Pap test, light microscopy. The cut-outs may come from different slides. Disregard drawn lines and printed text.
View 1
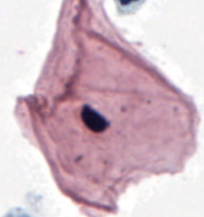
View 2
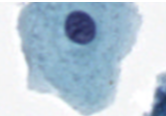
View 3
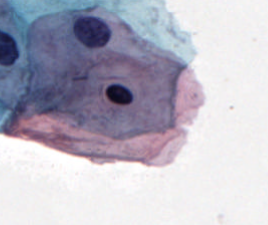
{"view_1": "superficial squamous cell(s)", "view_2": "intermediate squamous cell(s)", "view_3": "superficial squamous cell(s)"}